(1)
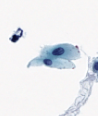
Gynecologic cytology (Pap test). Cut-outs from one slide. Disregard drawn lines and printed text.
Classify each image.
This shows parabasal cell(s).
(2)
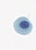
This shows parabasal cell(s).
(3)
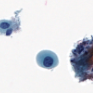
Interpretation: parabasal cell(s).
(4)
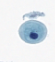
Interpretation: parabasal cell(s).
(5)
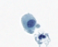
Parabasal cell(s). Category: normal cellular component.
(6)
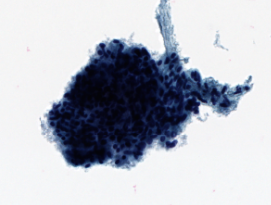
Seen here: parabasal cell(s) (category: normal cellular component).